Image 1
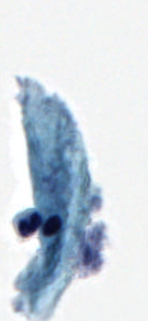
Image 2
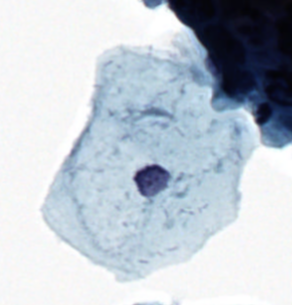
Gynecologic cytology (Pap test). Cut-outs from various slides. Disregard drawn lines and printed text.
Image 1: superficial squamous cell(s)
Image 2: intermediate squamous cell(s)